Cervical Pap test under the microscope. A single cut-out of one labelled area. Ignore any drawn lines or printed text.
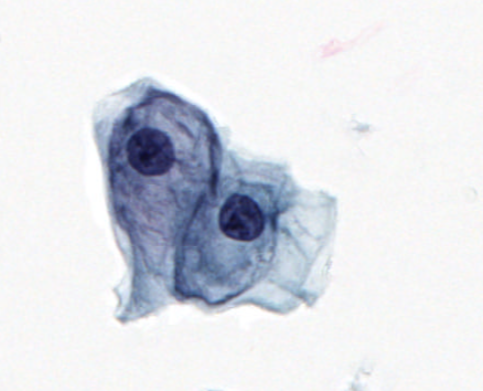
Finding: low-grade squamous intraepithelial lesion (LSIL)
Category: epithelial cell abnormality, squamous